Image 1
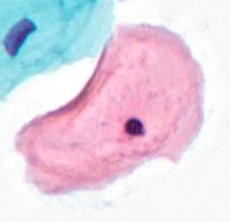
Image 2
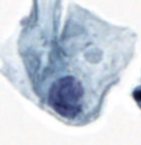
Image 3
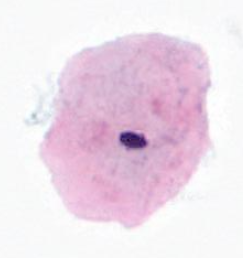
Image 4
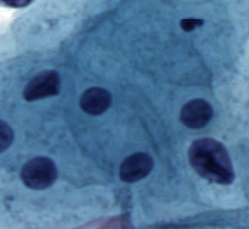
Papanicolaou-stained cervical cytology.
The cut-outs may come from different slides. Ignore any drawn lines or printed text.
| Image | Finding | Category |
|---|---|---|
| 1 | superficial squamous cell(s) | normal cellular component |
| 2 | intermediate squamous cell(s) | normal cellular component |
| 3 | superficial squamous cell(s) | normal cellular component |
| 4 | intermediate squamous cell(s) | normal cellular component |